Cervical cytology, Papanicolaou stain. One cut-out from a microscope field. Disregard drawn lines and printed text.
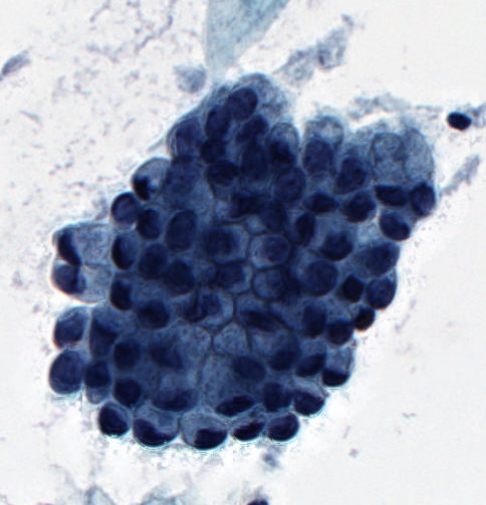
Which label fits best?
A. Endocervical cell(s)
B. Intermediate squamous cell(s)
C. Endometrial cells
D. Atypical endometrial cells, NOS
A. Endocervical cell(s)